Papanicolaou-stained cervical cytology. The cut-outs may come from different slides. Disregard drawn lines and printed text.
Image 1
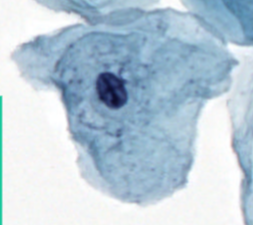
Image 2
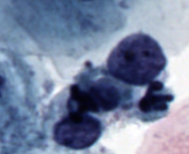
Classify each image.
Image 1: intermediate squamous cell(s)
Image 2: high-grade squamous intraepithelial lesion (HSIL)